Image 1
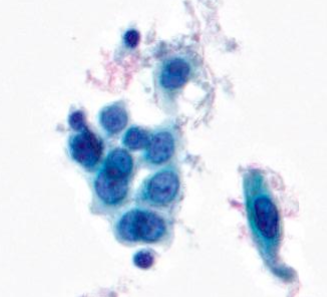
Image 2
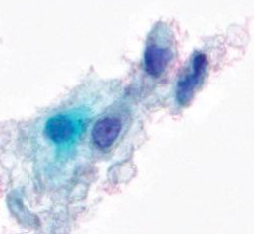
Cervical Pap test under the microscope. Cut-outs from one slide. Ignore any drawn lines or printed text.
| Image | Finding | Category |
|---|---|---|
| 1 | HSIL | epithelial cell abnormality, squamous |
| 2 | HSIL | epithelial cell abnormality, squamous |